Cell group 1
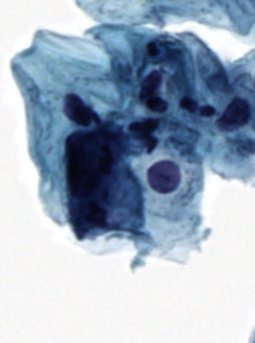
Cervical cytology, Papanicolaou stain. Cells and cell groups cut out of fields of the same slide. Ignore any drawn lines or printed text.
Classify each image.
Seen here: atypical squamous cells of undetermined significance (ASC-US) (category: epithelial cell abnormality, squamous).
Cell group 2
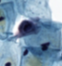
This shows atypical squamous cells of undetermined significance (ASC-US).
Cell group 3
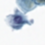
The finding here is squamous metaplasia.
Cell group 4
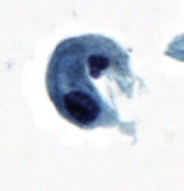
Read as squamous metaplasia.